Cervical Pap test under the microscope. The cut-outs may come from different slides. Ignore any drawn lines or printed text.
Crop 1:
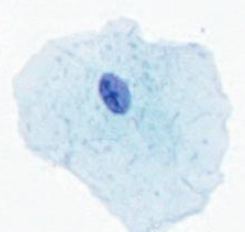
Interpretation: intermediate squamous cell(s).
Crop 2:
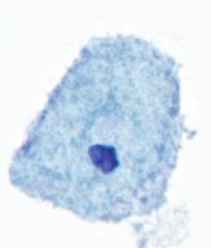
Seen here: intermediate squamous cell(s) (category: normal cellular component).
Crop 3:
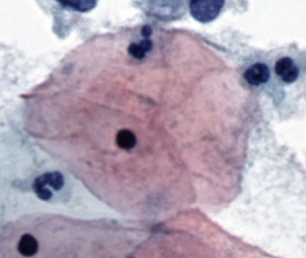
Superficial squamous cell(s).
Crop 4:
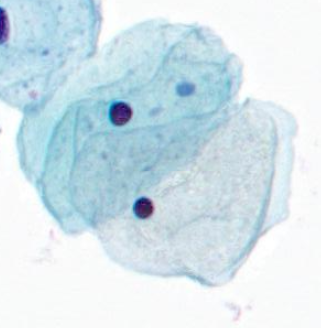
Superficial squamous cell(s).